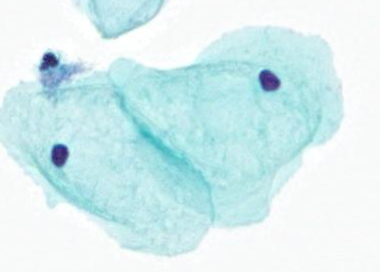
Pap test, light microscopy.
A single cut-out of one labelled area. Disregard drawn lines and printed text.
The finding here is superficial squamous cell(s).